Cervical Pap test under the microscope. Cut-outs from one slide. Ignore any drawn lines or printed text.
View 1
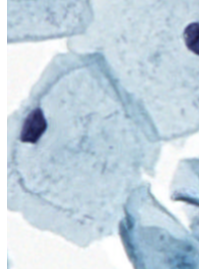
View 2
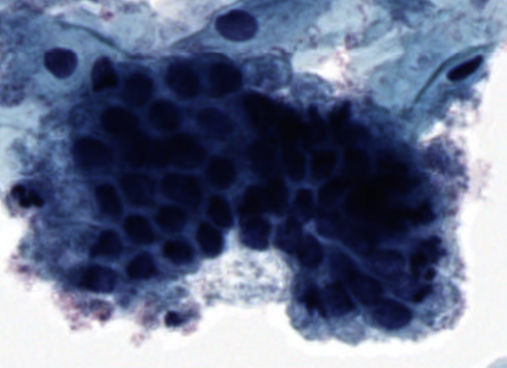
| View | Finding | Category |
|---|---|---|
| 1 | superficial squamous cell(s) | normal cellular component |
| 2 | endocervical glandular cell(s) | normal cellular component |